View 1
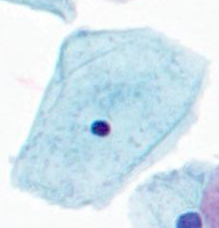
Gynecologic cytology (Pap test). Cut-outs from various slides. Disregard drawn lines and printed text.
Intermediate squamous cell(s).
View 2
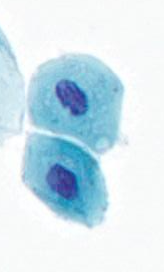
Squamous metaplasia. Category: non-neoplastic finding.
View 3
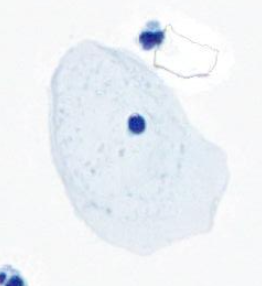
This shows superficial squamous cell(s).
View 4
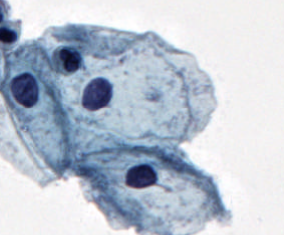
Read as intermediate squamous cell(s).
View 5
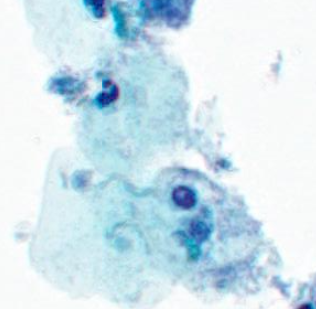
This shows Gardnerella vaginalis.